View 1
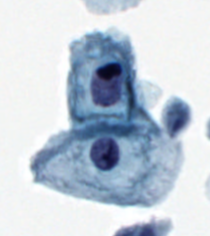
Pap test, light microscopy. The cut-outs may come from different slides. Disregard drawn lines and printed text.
Finding: squamous cell(s) with a perinuclear halo
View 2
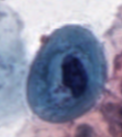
Finding: squamous metaplasia
Category: non-neoplastic finding
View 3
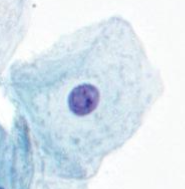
Finding: intermediate squamous cell(s)
Category: normal cellular component
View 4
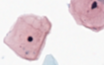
Finding: superficial squamous cell(s)
Category: normal cellular component
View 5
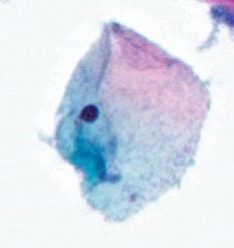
Finding: superficial squamous cell(s)
Category: normal cellular component
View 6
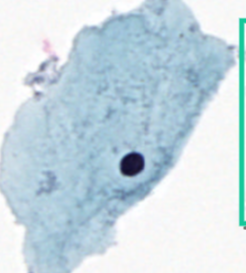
Finding: superficial squamous cell(s)
Category: normal cellular component
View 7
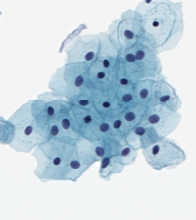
Finding: intermediate squamous cell(s)
Category: normal cellular component
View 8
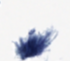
Finding: bacteria morphologically consistent with Actinomyces spp.
Category: organism